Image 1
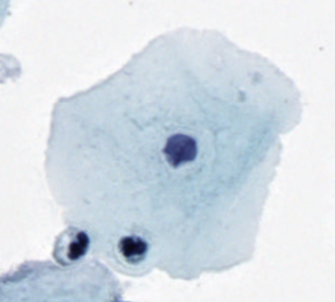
Cervical Pap test under the microscope.
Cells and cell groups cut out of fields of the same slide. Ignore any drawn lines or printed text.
Intermediate squamous cell(s). Category: normal cellular component.
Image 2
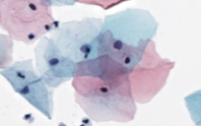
Interpretation: intermediate squamous cell(s).